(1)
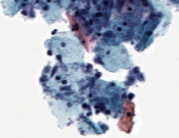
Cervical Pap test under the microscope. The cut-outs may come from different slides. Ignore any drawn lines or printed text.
Finding: Gardnerella vaginalis
Category: organism
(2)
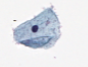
Finding: intermediate squamous cell(s)
Category: normal cellular component
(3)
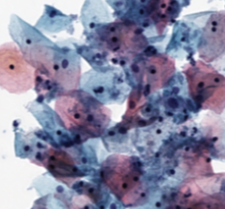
Finding: Gardnerella vaginalis
Category: organism